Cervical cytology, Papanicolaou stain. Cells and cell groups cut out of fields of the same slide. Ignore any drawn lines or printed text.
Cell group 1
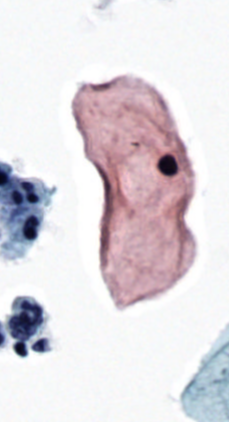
Interpretation: superficial squamous cell(s).
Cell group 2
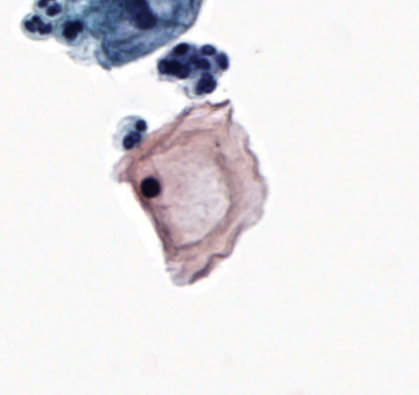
Interpretation: superficial squamous cell(s).
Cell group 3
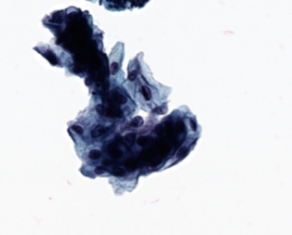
Interpretation: low-grade squamous intraepithelial lesion (LSIL).
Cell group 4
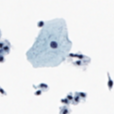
This shows intermediate squamous cell(s).
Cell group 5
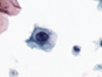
Seen here: low-grade squamous intraepithelial lesion (LSIL) (category: epithelial cell abnormality, squamous).
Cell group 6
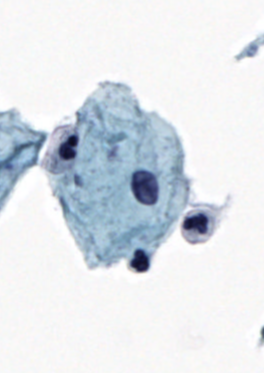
Intermediate squamous cell(s). Category: normal cellular component.